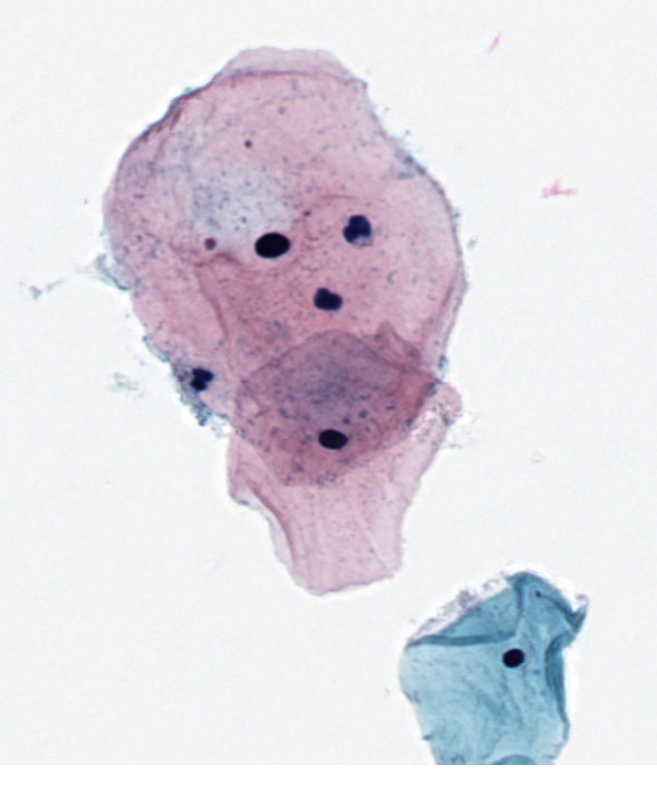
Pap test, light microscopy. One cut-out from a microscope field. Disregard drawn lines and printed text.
Superficial squamous cell(s).